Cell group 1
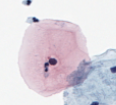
Cervical Pap test under the microscope.
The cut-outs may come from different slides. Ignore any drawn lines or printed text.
Superficial squamous cell(s).
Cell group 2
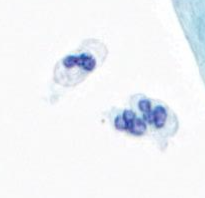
The finding here is polymorphonuclear neutrophil(s).